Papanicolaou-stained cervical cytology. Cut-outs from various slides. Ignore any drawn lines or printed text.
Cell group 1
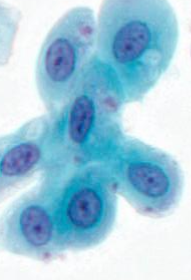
Squamous metaplasia.
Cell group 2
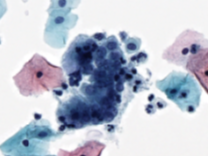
Endocervical glandular cell(s).
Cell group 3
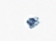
This shows polymorphonuclear neutrophil(s).
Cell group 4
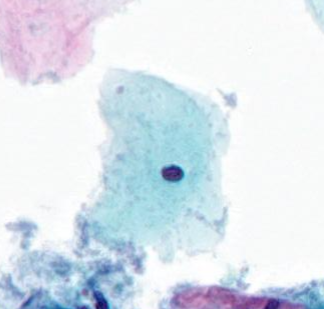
Seen here: superficial squamous cell(s) (category: normal cellular component).
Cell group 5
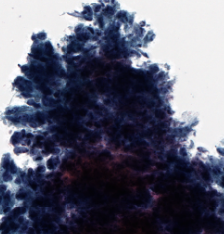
HSIL.